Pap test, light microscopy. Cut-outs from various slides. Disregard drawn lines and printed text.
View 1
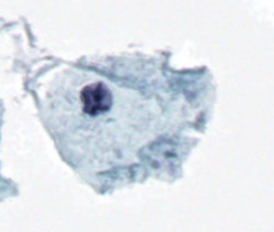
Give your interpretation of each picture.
Intermediate squamous cell(s).
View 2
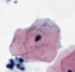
Read as superficial squamous cell(s).
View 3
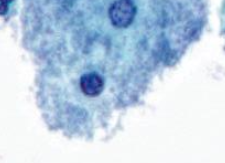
Shift in flora suggestive of bacterial vaginosis.